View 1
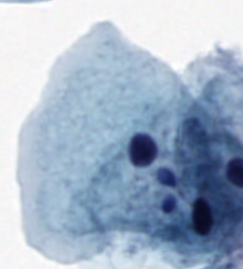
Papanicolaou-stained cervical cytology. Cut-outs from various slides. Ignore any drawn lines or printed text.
Finding: intermediate squamous cell(s)
Category: normal cellular component
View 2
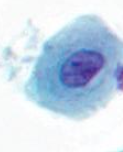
Finding: squamous metaplasia
Category: non-neoplastic finding
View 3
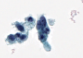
Finding: ASC-H
Category: epithelial cell abnormality, squamous
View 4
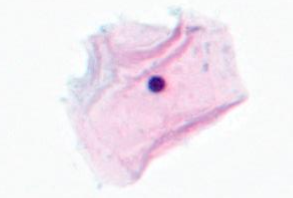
Finding: superficial squamous cell(s)
Category: normal cellular component
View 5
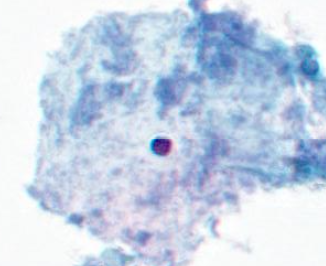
Finding: shift in flora suggestive of bacterial vaginosis
Category: organism
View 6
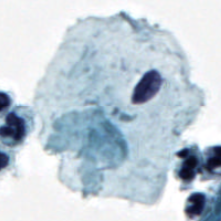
Finding: intermediate squamous cell(s)
Category: normal cellular component
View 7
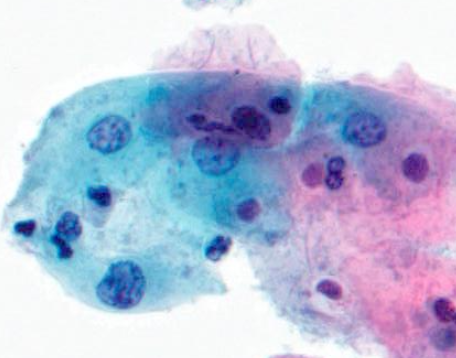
Finding: squamous cell(s) with repair
Category: non-neoplastic finding
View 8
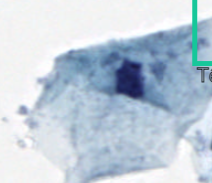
Finding: superficial squamous cell(s)
Category: normal cellular component